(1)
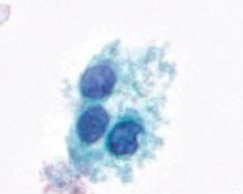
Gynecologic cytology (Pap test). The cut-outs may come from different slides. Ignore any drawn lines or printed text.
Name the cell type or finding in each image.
Interpretation: atypical endocervical cells, not otherwise specified.
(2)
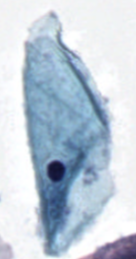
This shows superficial squamous cell(s).
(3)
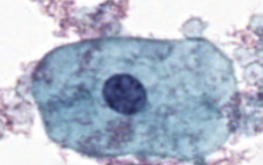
Squamous cell(s) with repair. Category: non-neoplastic finding.